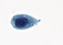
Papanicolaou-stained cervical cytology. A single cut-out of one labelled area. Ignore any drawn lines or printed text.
Squamous metaplasia. Category: non-neoplastic finding.